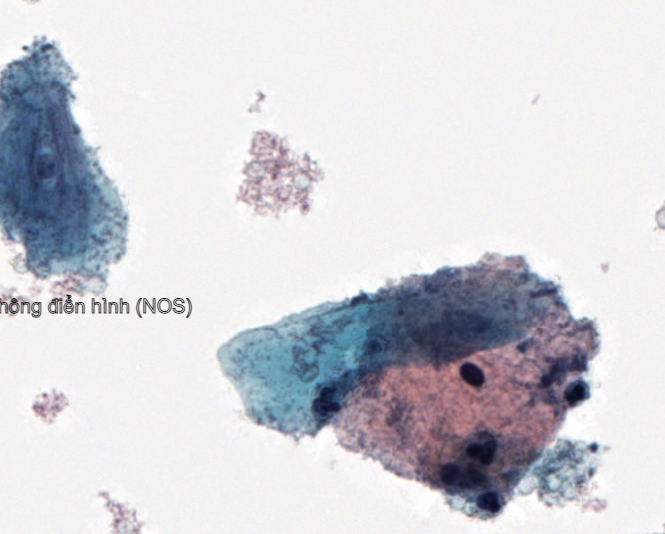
Papanicolaou-stained cervical cytology.
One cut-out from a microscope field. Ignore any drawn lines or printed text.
Seen here: squamous cell(s) with repair (category: non-neoplastic finding).